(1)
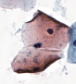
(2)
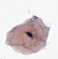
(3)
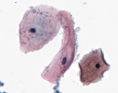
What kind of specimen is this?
Pap test, light microscopy.
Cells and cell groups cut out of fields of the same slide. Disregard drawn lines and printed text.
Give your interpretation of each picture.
Image 1: superficial squamous cell(s)
Image 2: superficial squamous cell(s)
Image 3: superficial squamous cell(s)